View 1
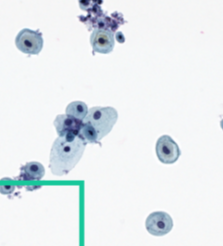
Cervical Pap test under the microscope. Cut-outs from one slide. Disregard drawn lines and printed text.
Seen here: parabasal cell(s) (category: normal cellular component).
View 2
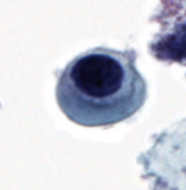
Read as high-grade squamous intraepithelial lesion (HSIL).
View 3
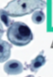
The finding here is high-grade squamous intraepithelial lesion (HSIL).
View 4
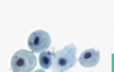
Interpretation: parabasal cell(s).